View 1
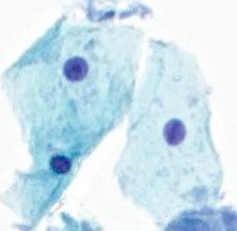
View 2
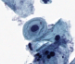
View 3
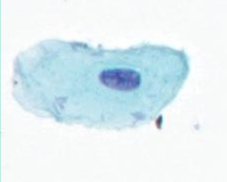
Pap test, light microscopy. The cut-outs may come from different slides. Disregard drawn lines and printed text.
View 1: intermediate squamous cell(s)
View 2: parabasal cell(s)
View 3: intermediate squamous cell(s)